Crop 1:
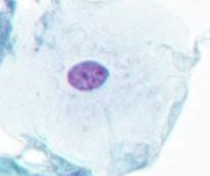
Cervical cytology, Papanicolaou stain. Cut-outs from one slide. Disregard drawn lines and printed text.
Intermediate squamous cell(s). Category: normal cellular component.
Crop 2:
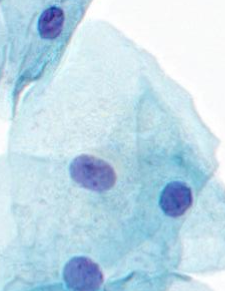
Read as intermediate squamous cell(s).
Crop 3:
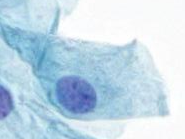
Intermediate squamous cell(s). Category: normal cellular component.